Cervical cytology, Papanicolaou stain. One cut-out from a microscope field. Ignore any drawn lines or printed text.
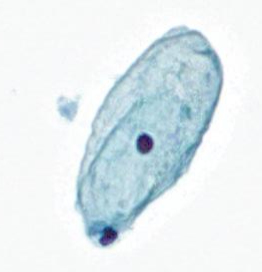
The finding here is superficial squamous cell(s).